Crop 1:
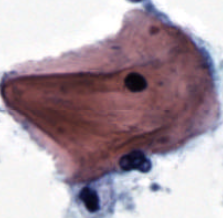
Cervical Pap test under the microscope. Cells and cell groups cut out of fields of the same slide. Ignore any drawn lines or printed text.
Superficial squamous cell(s).
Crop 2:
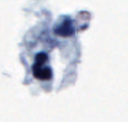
The finding here is polymorphonuclear neutrophil(s).
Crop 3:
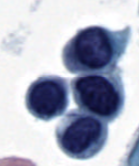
Read as high-grade squamous intraepithelial lesion (HSIL).
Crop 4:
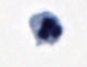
The finding here is polymorphonuclear neutrophil(s).
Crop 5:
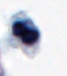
Read as polymorphonuclear neutrophil(s).
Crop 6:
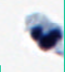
The finding here is polymorphonuclear neutrophil(s).
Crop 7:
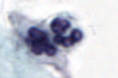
Polymorphonuclear neutrophil(s).
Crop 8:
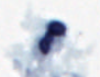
This shows polymorphonuclear neutrophil(s).